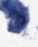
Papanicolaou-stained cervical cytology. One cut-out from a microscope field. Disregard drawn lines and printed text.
The finding here is low-grade squamous intraepithelial lesion (LSIL).